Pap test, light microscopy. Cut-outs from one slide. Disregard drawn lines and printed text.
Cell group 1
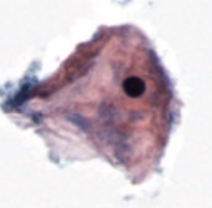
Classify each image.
Superficial squamous cell(s).
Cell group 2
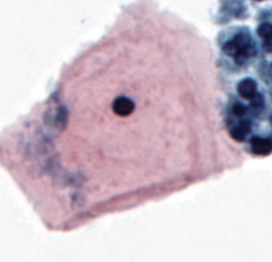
Superficial squamous cell(s).
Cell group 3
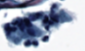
Endocervical cell(s). Category: normal cellular component.